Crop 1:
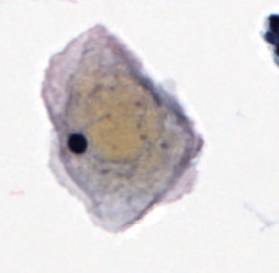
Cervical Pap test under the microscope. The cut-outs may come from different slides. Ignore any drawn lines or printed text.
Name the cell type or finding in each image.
This shows pregnancy-associated change.
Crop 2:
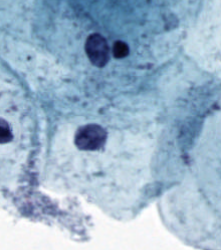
Intermediate squamous cell(s). Category: normal cellular component.
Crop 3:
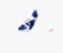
This shows neutrophil(s).
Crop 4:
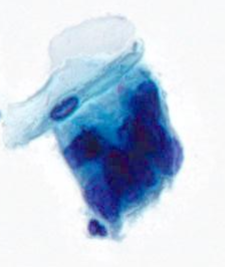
Read as endocervical glandular cell(s).